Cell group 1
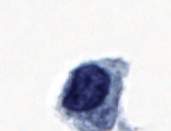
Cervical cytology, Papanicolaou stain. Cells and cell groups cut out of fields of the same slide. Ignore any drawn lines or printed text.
Finding: high-grade squamous intraepithelial lesion (HSIL)
Category: epithelial cell abnormality, squamous
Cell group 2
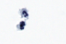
Finding: neutrophil(s)
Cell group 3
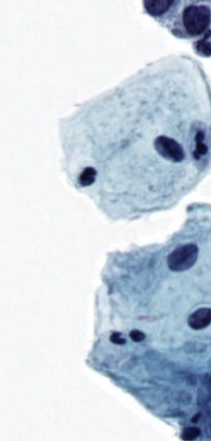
Finding: intermediate squamous cell(s)
Category: normal cellular component
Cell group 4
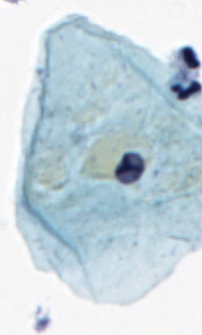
Finding: intermediate squamous cell(s)
Category: normal cellular component